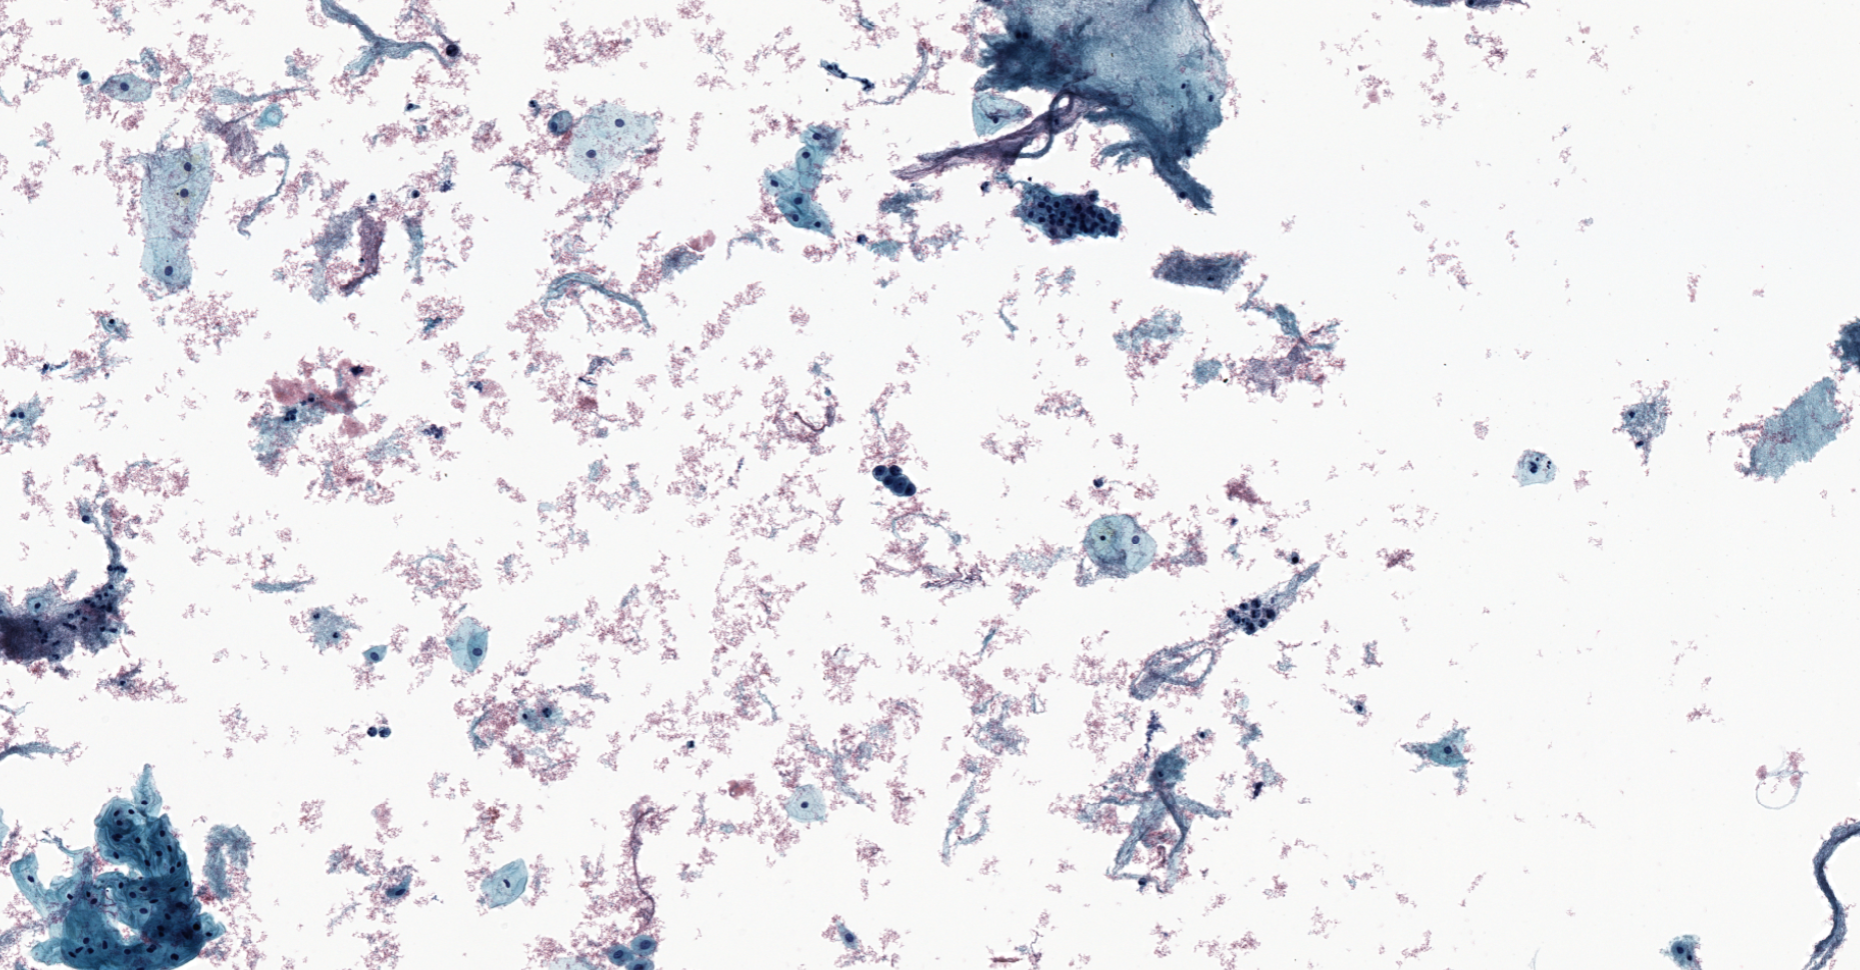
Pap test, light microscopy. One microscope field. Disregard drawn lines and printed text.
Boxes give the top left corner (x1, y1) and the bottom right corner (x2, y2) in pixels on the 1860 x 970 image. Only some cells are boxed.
- x1=371, y1=861, x2=437, y2=913: squamous metaplasia
- x1=991, y1=163, x2=1138, y2=268: endocervical glandular cell(s)